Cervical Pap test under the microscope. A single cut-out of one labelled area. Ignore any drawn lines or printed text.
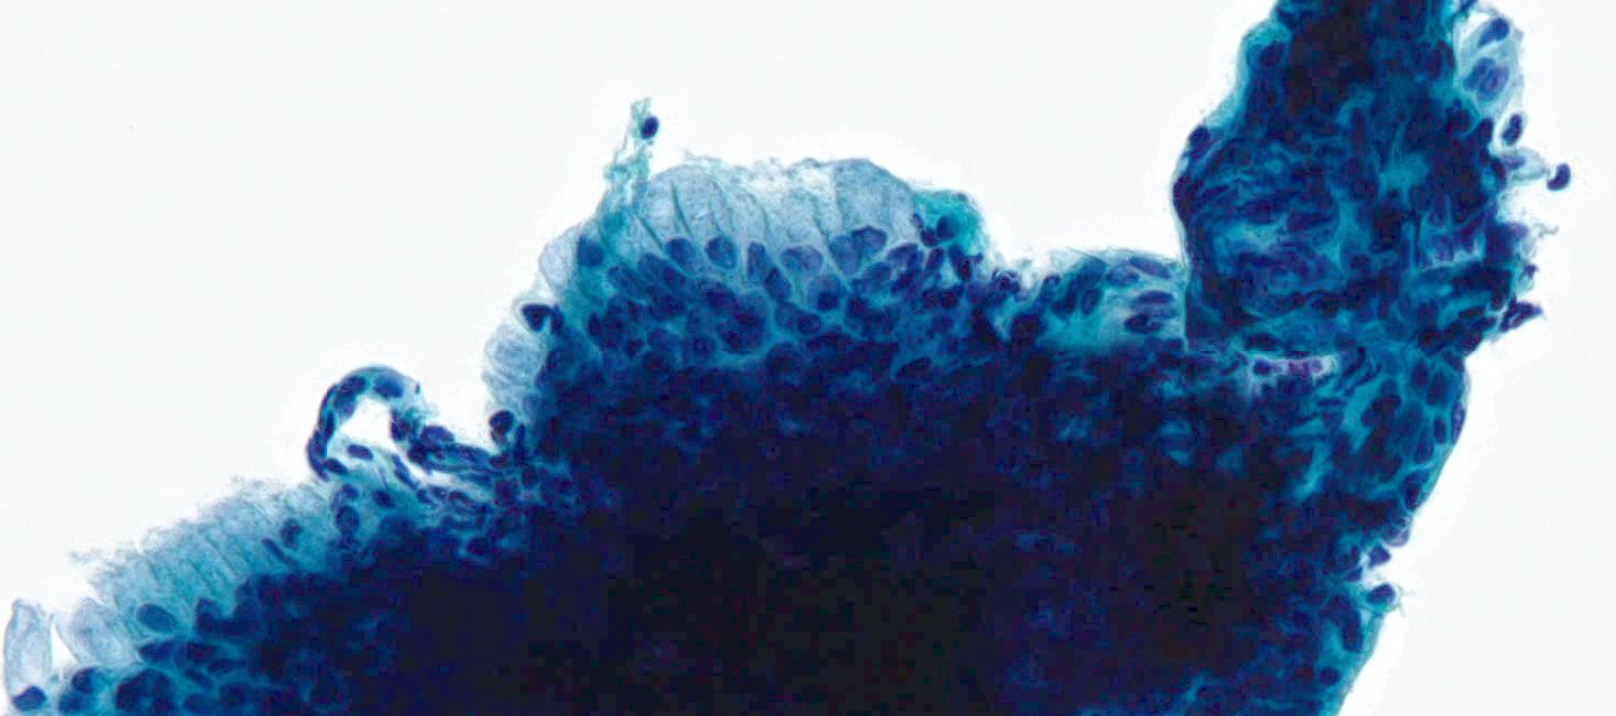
{"finding": "endocervical cell(s)", "category": "normal cellular component"}